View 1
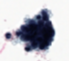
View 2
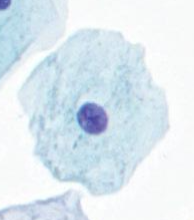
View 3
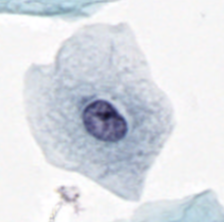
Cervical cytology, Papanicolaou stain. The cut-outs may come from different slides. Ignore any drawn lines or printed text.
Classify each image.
View 1: endometrial adenocarcinoma
View 2: intermediate squamous cell(s)
View 3: intermediate squamous cell(s)